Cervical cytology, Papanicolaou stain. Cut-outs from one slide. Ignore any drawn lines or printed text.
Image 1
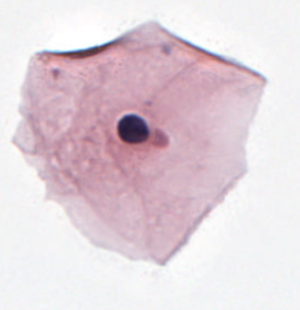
Finding: superficial squamous cell(s)
Category: normal cellular component
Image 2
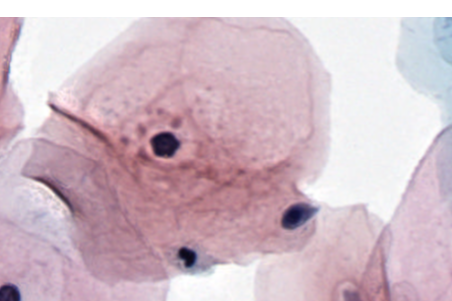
Finding: superficial squamous cell(s)
Category: normal cellular component
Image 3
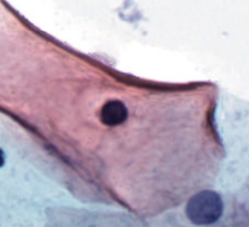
Finding: superficial squamous cell(s)
Category: normal cellular component